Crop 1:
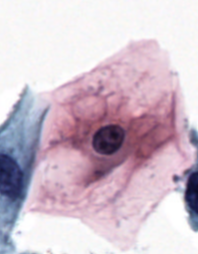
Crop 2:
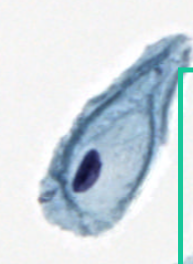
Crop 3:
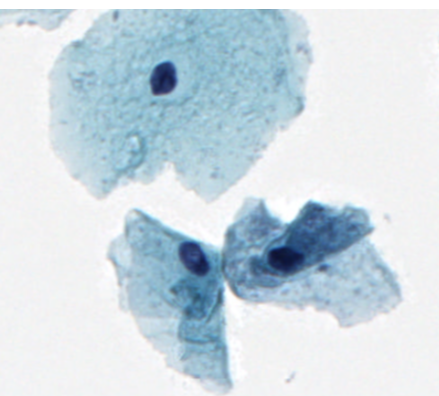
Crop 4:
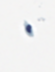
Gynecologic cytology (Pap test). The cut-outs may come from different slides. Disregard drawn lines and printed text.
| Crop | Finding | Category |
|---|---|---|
| 1 | superficial squamous cell(s) | normal cellular component |
| 2 | intermediate squamous cell(s) | normal cellular component |
| 3 | intermediate squamous cell(s) | normal cellular component |
| 4 | endocervical glandular cell(s) | normal cellular component |